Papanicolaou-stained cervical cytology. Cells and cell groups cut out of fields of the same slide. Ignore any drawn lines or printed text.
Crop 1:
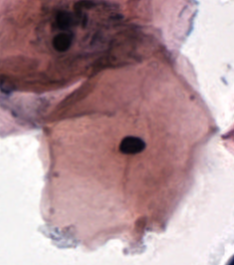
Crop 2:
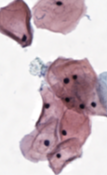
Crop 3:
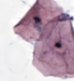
{"crop_1": "superficial squamous cell(s)", "crop_2": "superficial squamous cell(s)", "crop_3": "superficial squamous cell(s)"}